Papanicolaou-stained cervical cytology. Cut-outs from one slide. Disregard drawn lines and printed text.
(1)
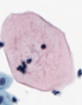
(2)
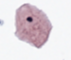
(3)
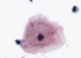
Image 1: superficial squamous cell(s)
Image 2: superficial squamous cell(s)
Image 3: superficial squamous cell(s)